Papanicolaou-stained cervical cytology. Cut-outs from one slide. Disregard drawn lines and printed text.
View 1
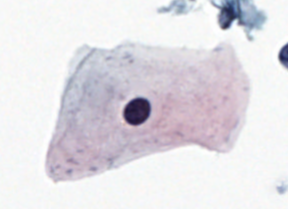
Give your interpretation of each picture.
This shows superficial squamous cell(s).
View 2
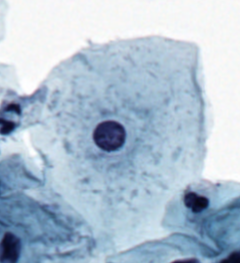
Read as intermediate squamous cell(s).
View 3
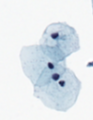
Interpretation: superficial squamous cell(s).
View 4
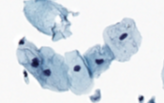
Read as superficial squamous cell(s).